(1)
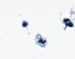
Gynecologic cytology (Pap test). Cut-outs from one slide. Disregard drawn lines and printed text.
Read as polymorphonuclear neutrophil(s).
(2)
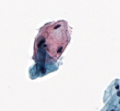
Keratotic change.
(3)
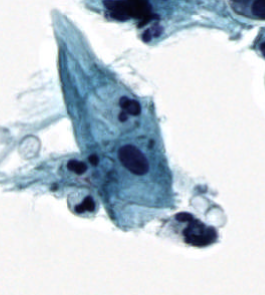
Intermediate squamous cell(s).
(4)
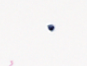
This shows polymorphonuclear neutrophil(s).
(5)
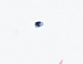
Read as polymorphonuclear neutrophil(s).